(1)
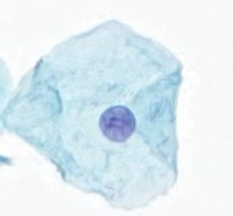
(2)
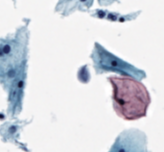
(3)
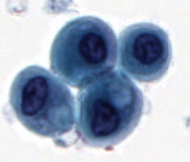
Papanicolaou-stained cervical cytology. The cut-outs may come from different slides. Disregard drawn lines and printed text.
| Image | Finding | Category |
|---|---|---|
| 1 | intermediate squamous cell(s) | normal cellular component |
| 2 | Trichomonas vaginalis | organism |
| 3 | squamous metaplasia | non-neoplastic finding |